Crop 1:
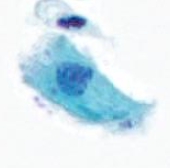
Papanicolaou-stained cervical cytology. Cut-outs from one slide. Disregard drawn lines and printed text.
Finding: squamous metaplasia
Category: non-neoplastic finding
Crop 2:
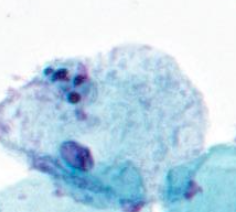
Finding: Gardnerella vaginalis (shift in flora suggestive of bacterial vaginosis)
Category: organism
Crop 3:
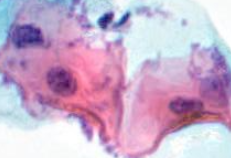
Finding: superficial squamous cell(s)
Category: normal cellular component
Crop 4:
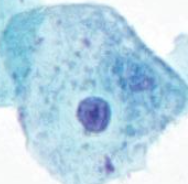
Finding: Gardnerella vaginalis (shift in flora suggestive of bacterial vaginosis)
Category: organism
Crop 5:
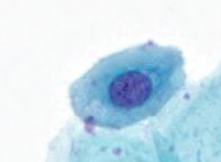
Finding: squamous metaplasia
Category: non-neoplastic finding
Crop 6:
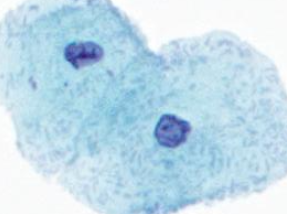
Finding: Gardnerella vaginalis (shift in flora suggestive of bacterial vaginosis)
Category: organism